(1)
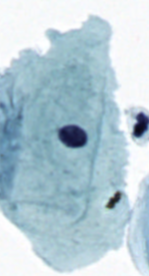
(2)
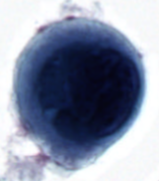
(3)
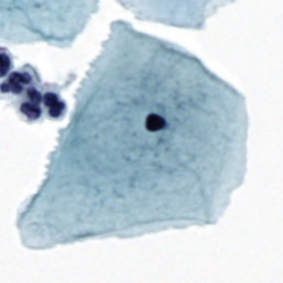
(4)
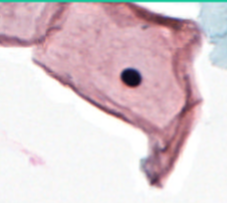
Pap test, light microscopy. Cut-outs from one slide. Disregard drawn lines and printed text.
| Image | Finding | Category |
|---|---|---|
| 1 | intermediate squamous cell(s) | normal cellular component |
| 2 | LSIL | epithelial cell abnormality, squamous |
| 3 | superficial squamous cell(s) | normal cellular component |
| 4 | superficial squamous cell(s) | normal cellular component |